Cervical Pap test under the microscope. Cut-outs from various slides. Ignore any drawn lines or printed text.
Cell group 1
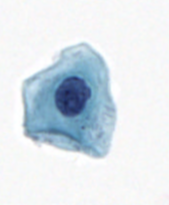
Intermediate squamous cell(s).
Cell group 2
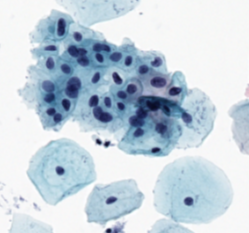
Read as LSIL.
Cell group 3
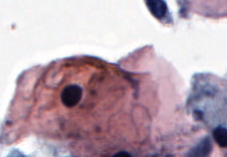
Interpretation: superficial squamous cell(s).
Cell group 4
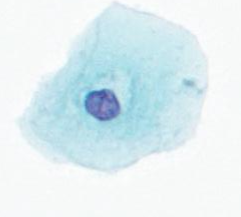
Read as intermediate squamous cell(s).
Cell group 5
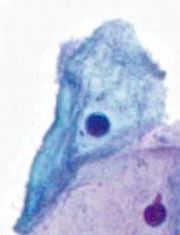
Seen here: Gardnerella vaginalis (shift in flora suggestive of bacterial vaginosis) (category: organism).